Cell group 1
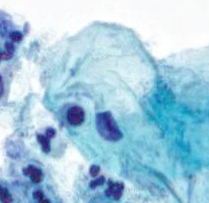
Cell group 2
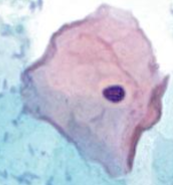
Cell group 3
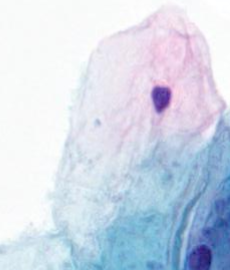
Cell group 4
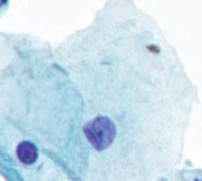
Pap test, light microscopy.
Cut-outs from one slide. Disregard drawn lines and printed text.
Cell group 1: intermediate squamous cell(s)
Cell group 2: superficial squamous cell(s)
Cell group 3: superficial squamous cell(s)
Cell group 4: intermediate squamous cell(s)